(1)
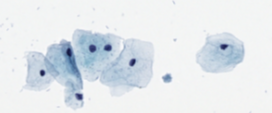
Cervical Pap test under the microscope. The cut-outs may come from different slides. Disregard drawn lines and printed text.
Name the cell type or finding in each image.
Interpretation: superficial squamous cell(s).
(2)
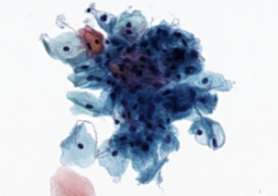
Candida spp. Category: organism.
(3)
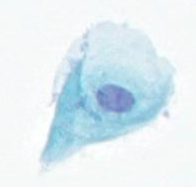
Interpretation: intermediate squamous cell(s).
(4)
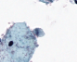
This shows Trichomonas vaginalis.
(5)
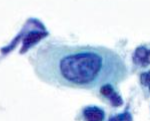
ASC-H.